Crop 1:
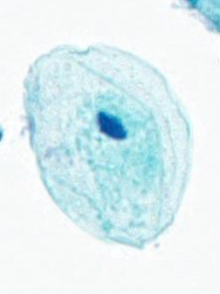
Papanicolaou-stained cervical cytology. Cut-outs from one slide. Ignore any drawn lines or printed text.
{"finding": "intermediate squamous cell(s)", "category": "normal cellular component"}
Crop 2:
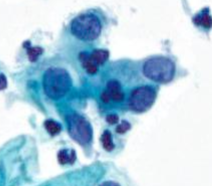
{"finding": "squamous metaplasia", "category": "non-neoplastic finding"}
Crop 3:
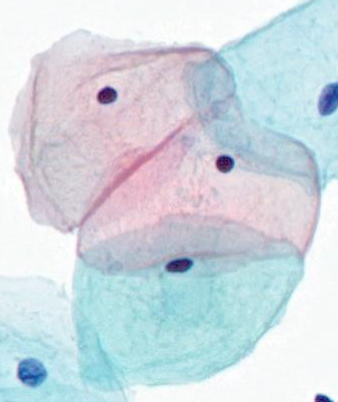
{"finding": "superficial squamous cell(s)", "category": "normal cellular component"}
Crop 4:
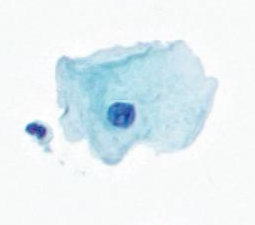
{"finding": "intermediate squamous cell(s)", "category": "normal cellular component"}